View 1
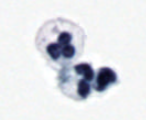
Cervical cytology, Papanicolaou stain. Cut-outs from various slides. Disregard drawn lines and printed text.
Neutrophil(s).
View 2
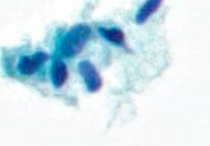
Interpretation: squamous metaplasia.
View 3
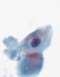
Seen here: parabasal cell(s) (category: normal cellular component).
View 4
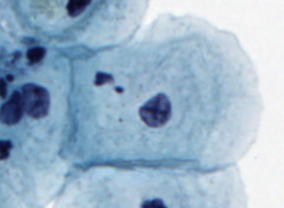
This shows intermediate squamous cell(s).
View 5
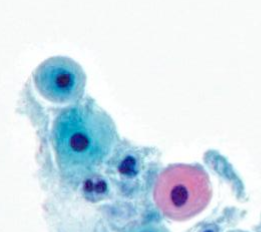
Interpretation: squamous metaplasia.
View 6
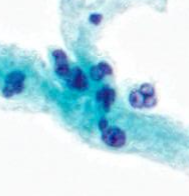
The finding here is neutrophil(s).